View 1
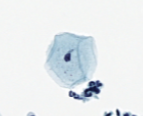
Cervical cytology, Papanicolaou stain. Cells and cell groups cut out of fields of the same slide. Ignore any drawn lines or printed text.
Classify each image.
The finding here is intermediate squamous cell(s).
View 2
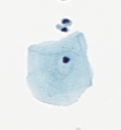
This shows superficial squamous cell(s).
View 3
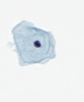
Intermediate squamous cell(s). Category: normal cellular component.
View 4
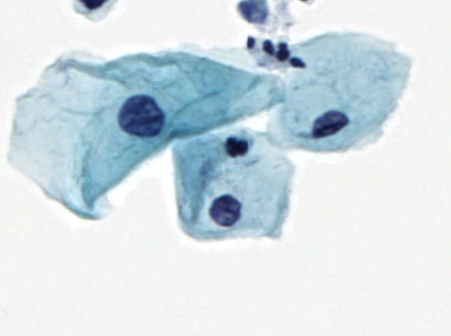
The finding here is intermediate squamous cell(s).
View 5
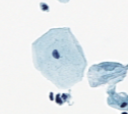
Interpretation: intermediate squamous cell(s).
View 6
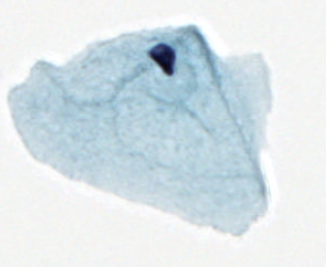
Intermediate squamous cell(s).